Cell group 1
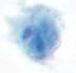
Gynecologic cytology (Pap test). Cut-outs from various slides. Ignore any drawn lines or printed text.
The finding here is Trichomonas vaginalis.
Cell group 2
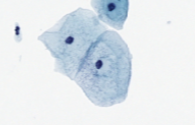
This shows intermediate squamous cell(s).
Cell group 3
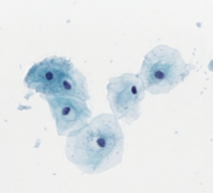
This shows superficial squamous cell(s).
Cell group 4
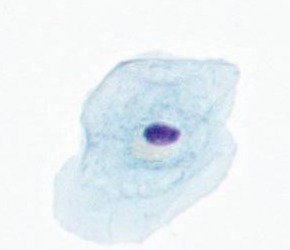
This shows intermediate squamous cell(s).
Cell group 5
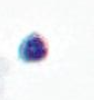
This shows neutrophil(s).
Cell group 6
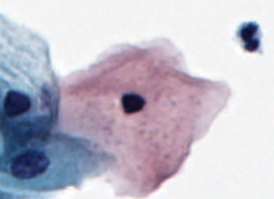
The finding here is superficial squamous cell(s).